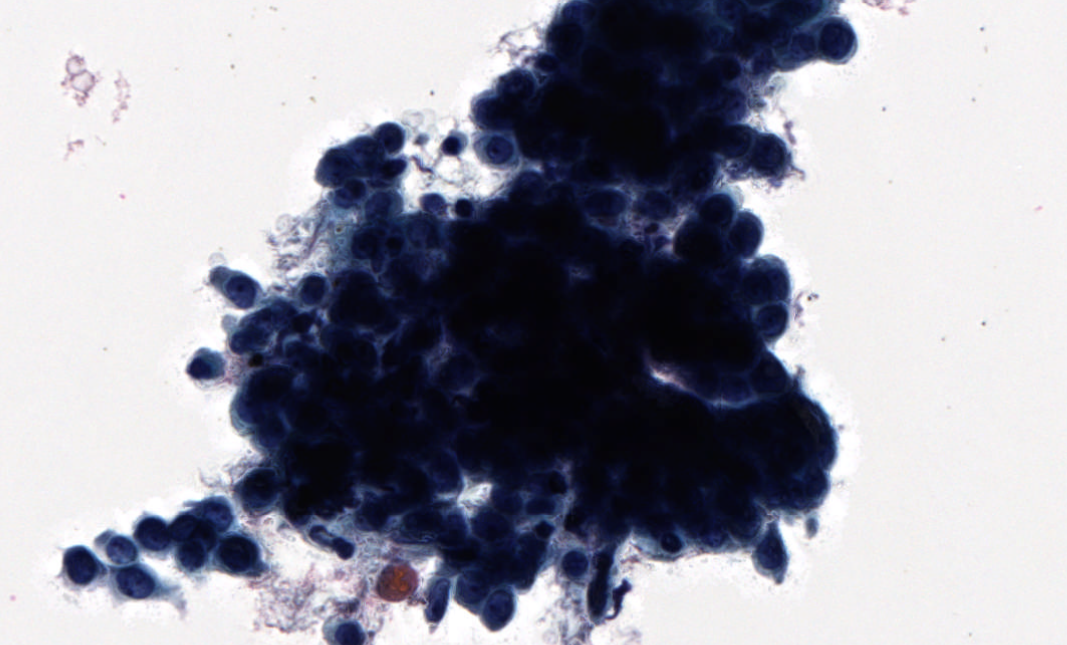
Gynecologic cytology (Pap test).
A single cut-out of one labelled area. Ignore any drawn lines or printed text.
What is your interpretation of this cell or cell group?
Interpretation: atypical squamous cells, cannot exclude HSIL (ASC-H).